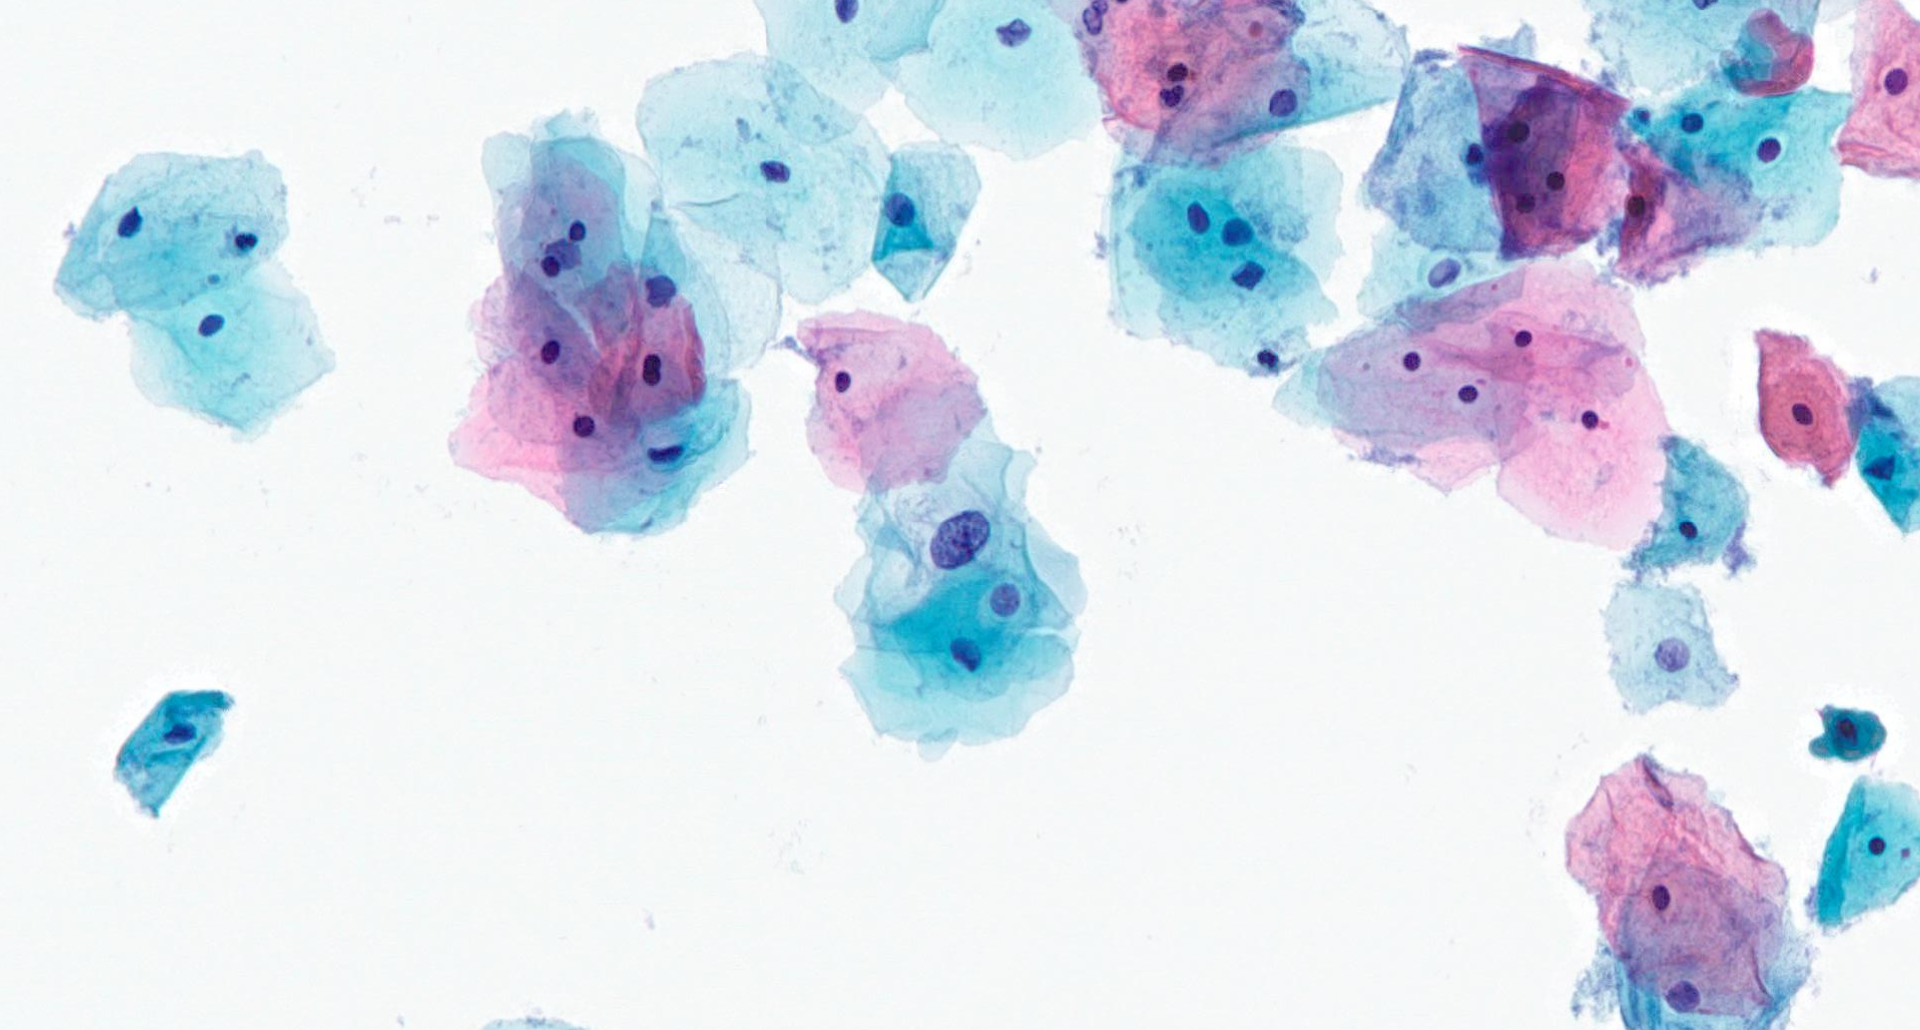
Pap test, light microscopy.
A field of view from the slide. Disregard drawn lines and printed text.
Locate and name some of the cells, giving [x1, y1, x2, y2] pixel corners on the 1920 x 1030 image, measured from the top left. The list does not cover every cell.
- [20, 110, 370, 426]: intermediate squamous cell(s)
- [92, 654, 286, 846]: intermediate squamous cell(s)
- [841, 419, 1085, 715]: atypical squamous cells of undetermined significance (ASC-US)